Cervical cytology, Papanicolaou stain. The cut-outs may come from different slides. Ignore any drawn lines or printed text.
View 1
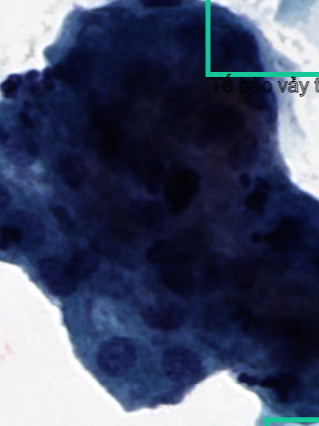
The finding here is endocervical glandular cell(s).
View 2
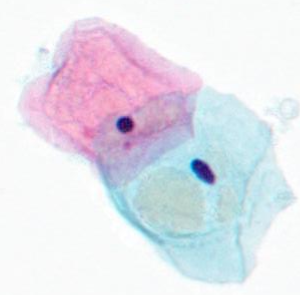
Interpretation: superficial squamous cell(s).
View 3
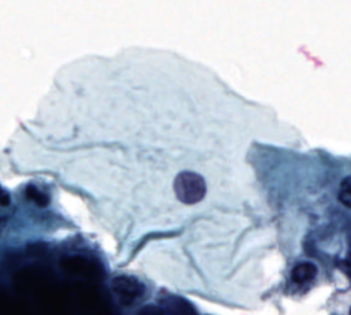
Superficial squamous cell(s). Category: normal cellular component.